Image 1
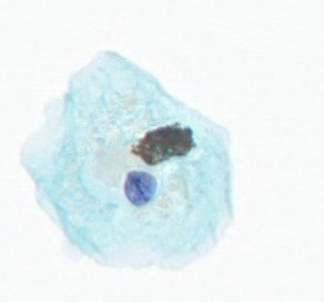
Cervical Pap test under the microscope.
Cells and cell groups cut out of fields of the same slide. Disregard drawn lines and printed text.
{"finding": "intermediate squamous cell(s)", "category": "normal cellular component"}
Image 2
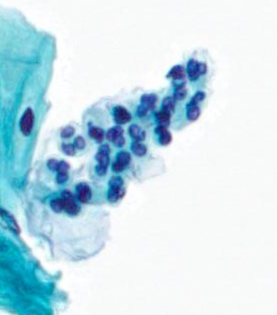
{"finding": "neutrophil(s)"}
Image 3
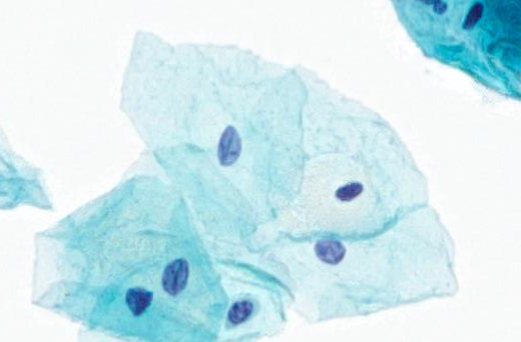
{"finding": "intermediate squamous cell(s)", "category": "normal cellular component"}
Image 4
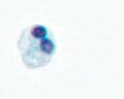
{"finding": "neutrophil(s)"}
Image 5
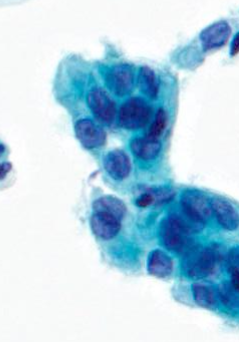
{"finding": "endocervical cell(s)", "category": "normal cellular component"}
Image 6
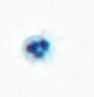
{"finding": "neutrophil(s)"}